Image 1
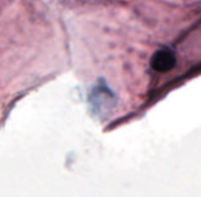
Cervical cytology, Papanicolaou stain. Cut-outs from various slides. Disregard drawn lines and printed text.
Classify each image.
Read as Trichomonas vaginalis.
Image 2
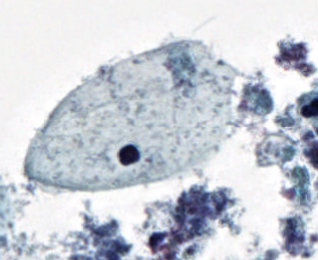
Superficial squamous cell(s).
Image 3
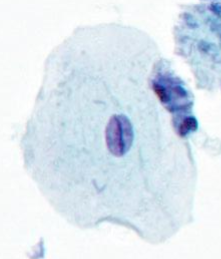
Interpretation: intermediate squamous cell(s).
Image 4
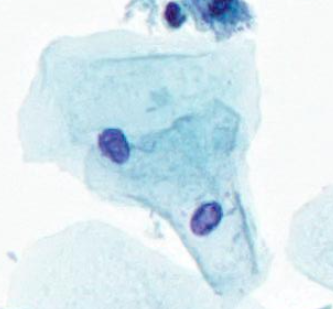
Seen here: superficial squamous cell(s) (category: normal cellular component).
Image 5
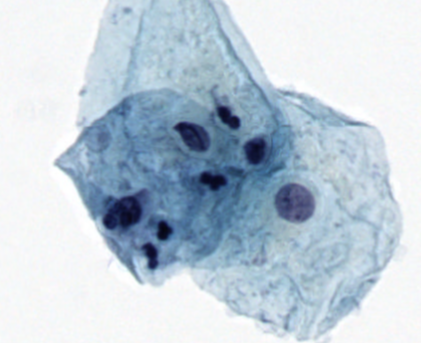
This shows intermediate squamous cell(s).
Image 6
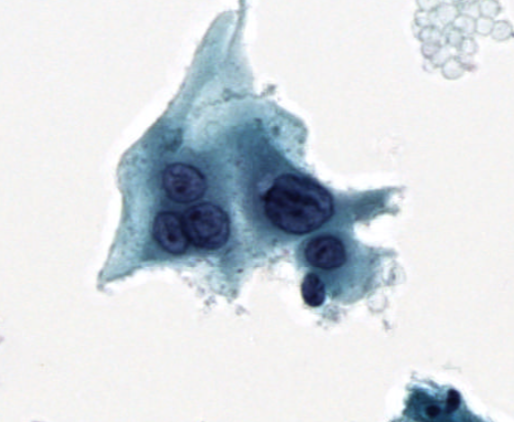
This shows HSV-infected cell(s).